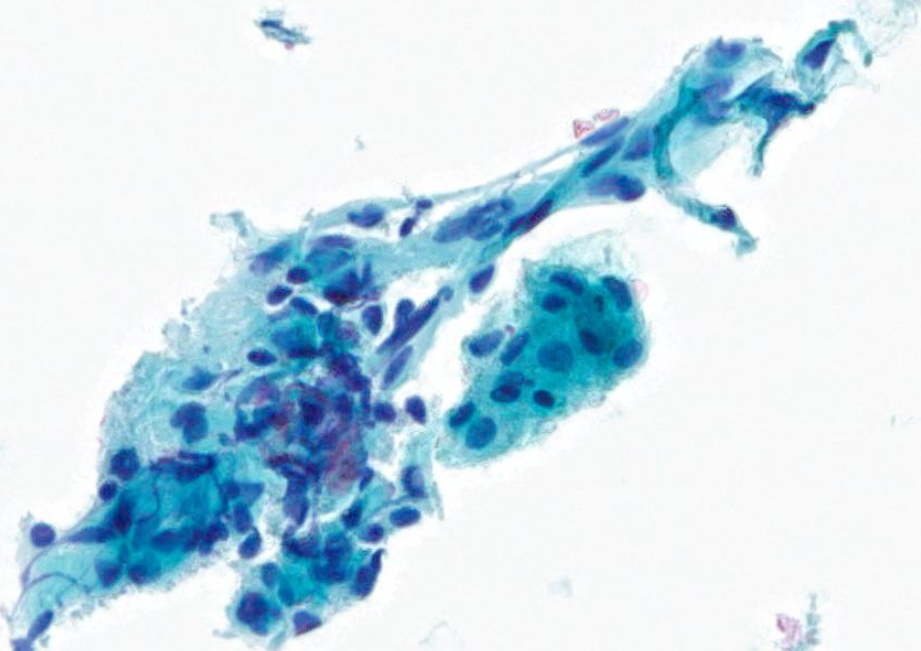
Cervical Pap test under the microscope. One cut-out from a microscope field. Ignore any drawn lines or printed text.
Squamous metaplasia. Category: non-neoplastic finding.